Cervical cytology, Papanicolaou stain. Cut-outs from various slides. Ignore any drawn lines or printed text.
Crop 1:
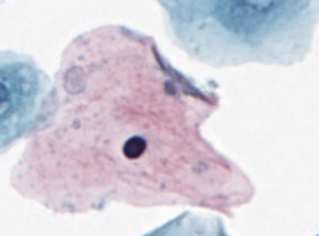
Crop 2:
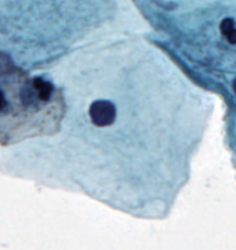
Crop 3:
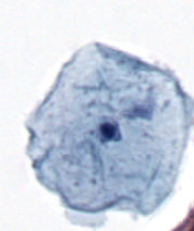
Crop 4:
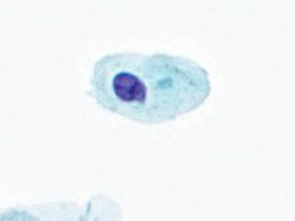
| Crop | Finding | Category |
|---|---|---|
| 1 | superficial squamous cell(s) | normal cellular component |
| 2 | superficial squamous cell(s) | normal cellular component |
| 3 | superficial squamous cell(s) | normal cellular component |
| 4 | squamous metaplasia | non-neoplastic finding |